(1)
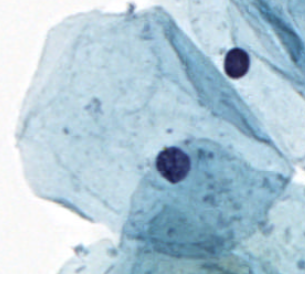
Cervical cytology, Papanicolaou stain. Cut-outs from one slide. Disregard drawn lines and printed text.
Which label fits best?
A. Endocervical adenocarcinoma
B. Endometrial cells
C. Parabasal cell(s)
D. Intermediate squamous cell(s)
D. Intermediate squamous cell(s)
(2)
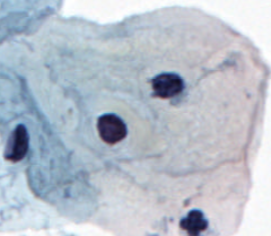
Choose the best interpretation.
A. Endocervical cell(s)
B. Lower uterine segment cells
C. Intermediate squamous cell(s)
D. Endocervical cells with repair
C. Intermediate squamous cell(s)
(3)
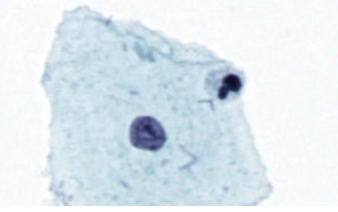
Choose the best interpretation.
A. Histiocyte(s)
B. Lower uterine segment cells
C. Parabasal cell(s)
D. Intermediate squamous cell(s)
D. Intermediate squamous cell(s)